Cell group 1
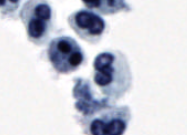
Gynecologic cytology (Pap test).
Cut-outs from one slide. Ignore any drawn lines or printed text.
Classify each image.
The finding here is neutrophil(s).
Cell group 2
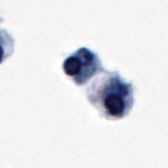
Interpretation: neutrophil(s).
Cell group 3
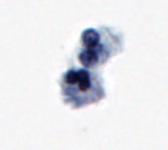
Neutrophil(s).
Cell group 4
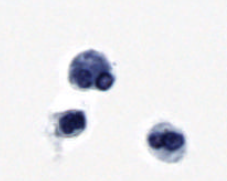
Neutrophil(s).
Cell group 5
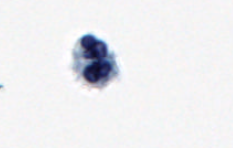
This shows neutrophil(s).